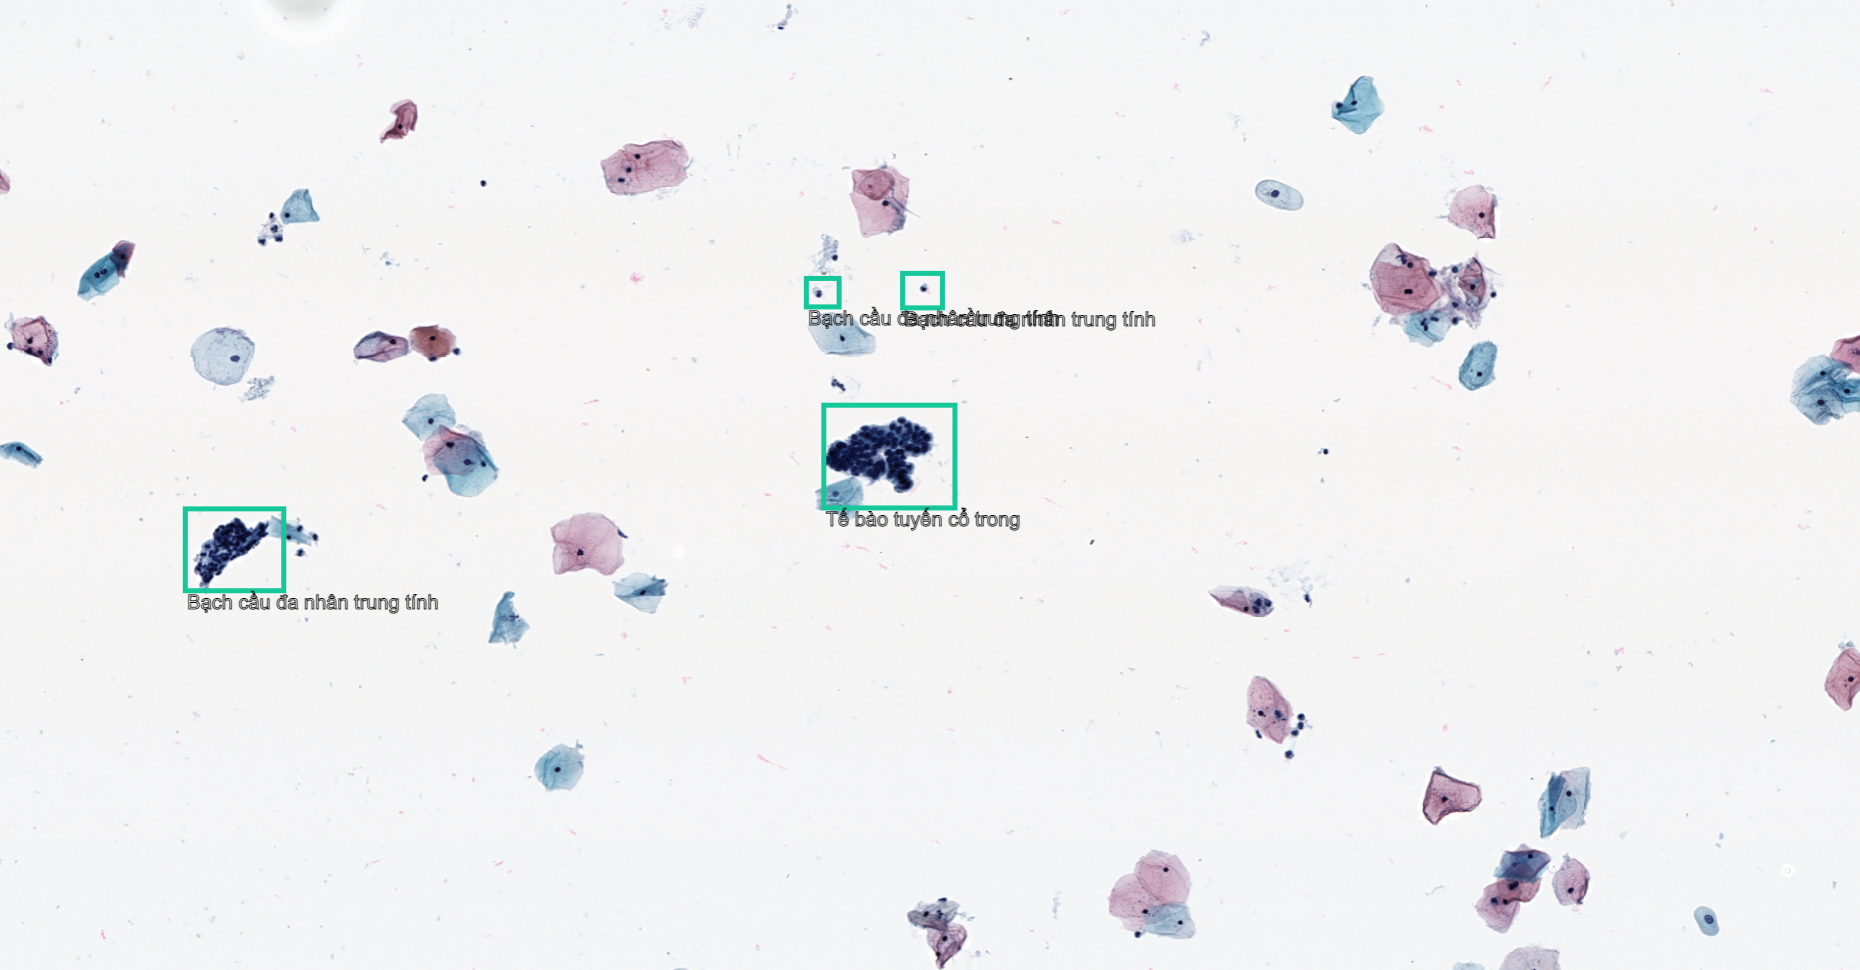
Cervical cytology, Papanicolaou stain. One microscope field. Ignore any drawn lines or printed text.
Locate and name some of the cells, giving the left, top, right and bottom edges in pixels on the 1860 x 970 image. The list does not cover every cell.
Polymorphonuclear neutrophil(s) at left=22, top=338, right=72, bottom=371
Polymorphonuclear neutrophil(s) at left=185, top=509, right=284, bottom=591
Polymorphonuclear neutrophil(s) at left=251, top=212, right=297, bottom=266
Polymorphonuclear neutrophil(s) at left=271, top=534, right=330, bottom=582
Polymorphonuclear neutrophil(s) at left=418, top=341, right=476, bottom=373
Endocervical cell(s) at left=824, top=405, right=955, bottom=508
Polymorphonuclear neutrophil(s) at left=903, top=273, right=942, bottom=308
Polymorphonuclear neutrophil(s) at left=1275, top=705, right=1333, bottom=780